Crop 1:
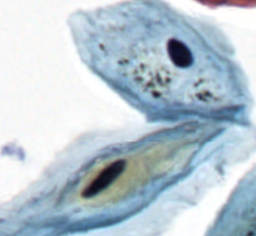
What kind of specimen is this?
Cervical cytology, Papanicolaou stain.
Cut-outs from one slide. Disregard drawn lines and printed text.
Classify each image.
Read as superficial squamous cell(s).
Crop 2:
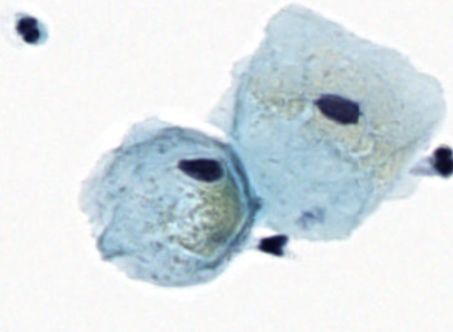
The finding here is superficial squamous cell(s).
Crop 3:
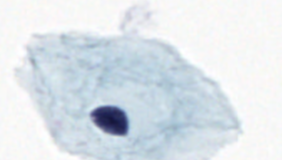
Seen here: intermediate squamous cell(s) (category: normal cellular component).